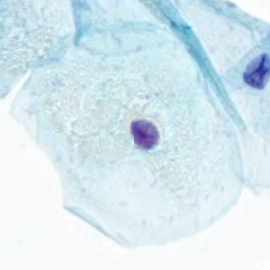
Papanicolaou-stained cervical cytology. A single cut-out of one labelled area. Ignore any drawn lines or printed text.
Interpretation: ASC-US.